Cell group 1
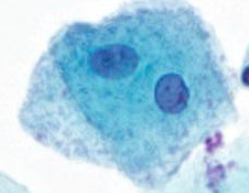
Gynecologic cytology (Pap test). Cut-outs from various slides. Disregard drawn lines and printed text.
This shows shift in flora suggestive of bacterial vaginosis.
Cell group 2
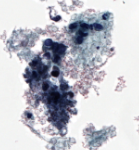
Interpretation: HSIL.